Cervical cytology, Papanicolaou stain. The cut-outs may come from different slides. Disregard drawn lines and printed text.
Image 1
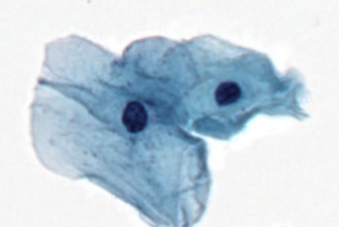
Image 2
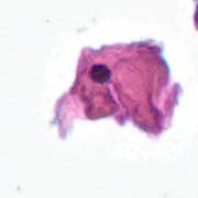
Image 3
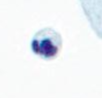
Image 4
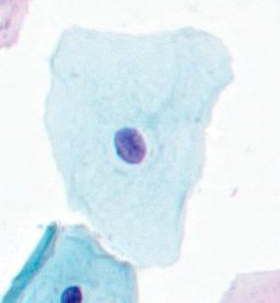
Image 1: intermediate squamous cell(s)
Image 2: superficial squamous cell(s)
Image 3: polymorphonuclear neutrophil(s)
Image 4: intermediate squamous cell(s)